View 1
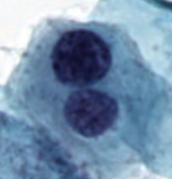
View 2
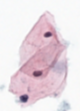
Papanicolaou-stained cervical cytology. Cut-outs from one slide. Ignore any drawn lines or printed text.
{"view_1": "ASC-US", "view_2": "superficial squamous cell(s)"}